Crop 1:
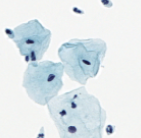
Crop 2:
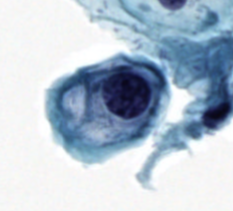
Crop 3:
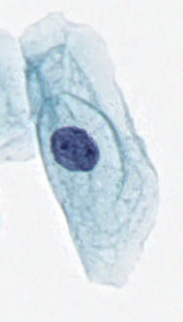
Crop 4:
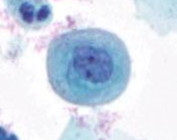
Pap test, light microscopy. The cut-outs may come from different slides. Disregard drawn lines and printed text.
Crop 1: intermediate squamous cell(s)
Crop 2: low-grade squamous intraepithelial lesion (LSIL)
Crop 3: intermediate squamous cell(s)
Crop 4: parabasal cell(s)